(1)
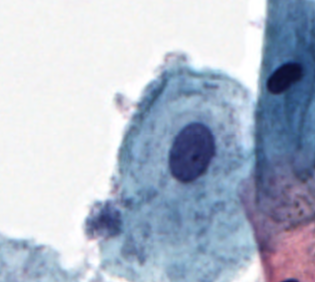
Cervical cytology, Papanicolaou stain.
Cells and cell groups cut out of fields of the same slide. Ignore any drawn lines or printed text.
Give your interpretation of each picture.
This shows atypical squamous cells of undetermined significance (ASC-US).
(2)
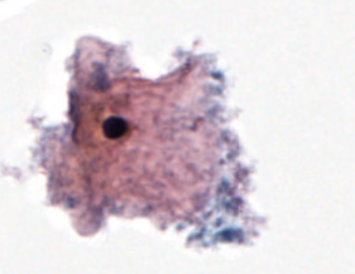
Read as superficial squamous cell(s).
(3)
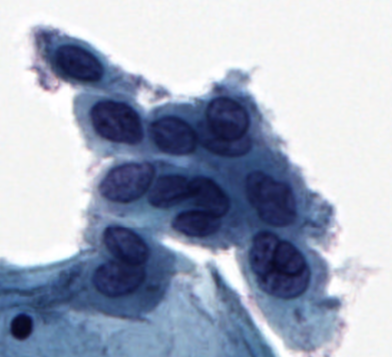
Seen here: HSIL (category: epithelial cell abnormality, squamous).
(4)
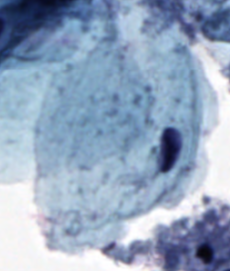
Seen here: superficial squamous cell(s) (category: normal cellular component).